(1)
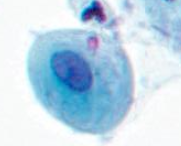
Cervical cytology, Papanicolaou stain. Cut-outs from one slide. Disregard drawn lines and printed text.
Read as squamous metaplasia.
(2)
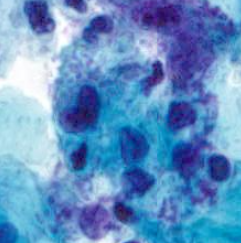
Read as Gardnerella vaginalis (shift in flora suggestive of bacterial vaginosis).